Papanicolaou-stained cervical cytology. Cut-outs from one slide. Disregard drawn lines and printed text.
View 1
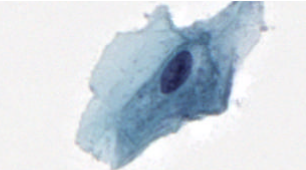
This shows intermediate squamous cell(s).
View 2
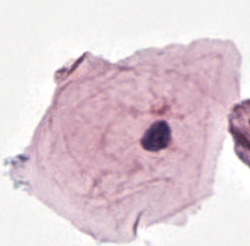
Read as superficial squamous cell(s).
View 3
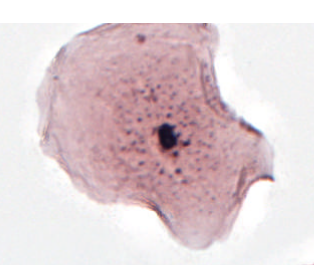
Seen here: superficial squamous cell(s) (category: normal cellular component).
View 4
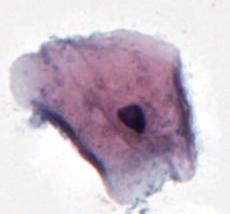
Read as superficial squamous cell(s).